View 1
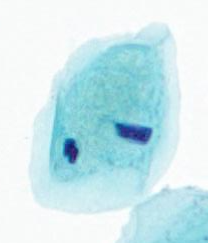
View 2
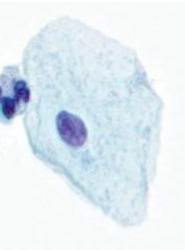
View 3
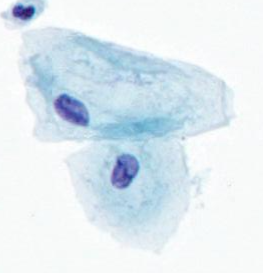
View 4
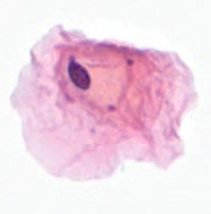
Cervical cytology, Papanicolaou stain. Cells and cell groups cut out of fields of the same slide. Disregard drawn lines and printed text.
{"view_1": "superficial squamous cell(s)", "view_2": "intermediate squamous cell(s)", "view_3": "intermediate squamous cell(s)", "view_4": "superficial squamous cell(s)"}